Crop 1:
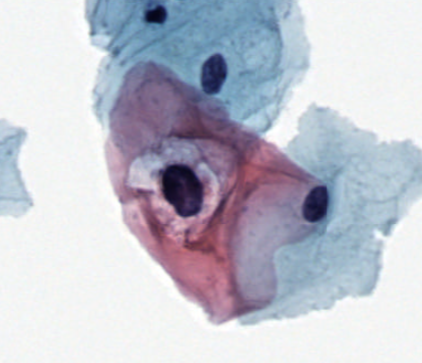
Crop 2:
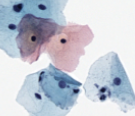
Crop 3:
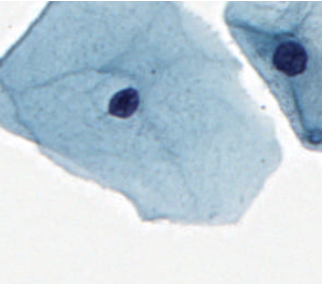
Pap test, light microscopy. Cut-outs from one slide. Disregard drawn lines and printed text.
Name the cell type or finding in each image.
Crop 1: LSIL
Crop 2: superficial squamous cell(s)
Crop 3: intermediate squamous cell(s)